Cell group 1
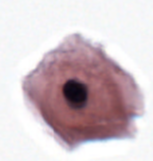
Pap test, light microscopy.
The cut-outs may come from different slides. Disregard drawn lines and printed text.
ASC-US.
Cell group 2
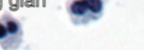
Polymorphonuclear neutrophil(s).
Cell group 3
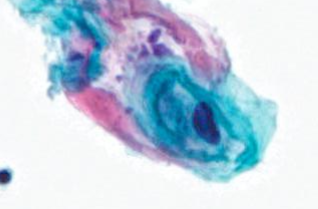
Seen here: ASC-US (category: epithelial cell abnormality, squamous).
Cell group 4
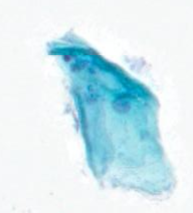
This shows superficial squamous cell(s).
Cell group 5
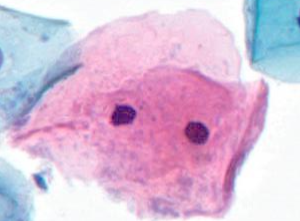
Superficial squamous cell(s).